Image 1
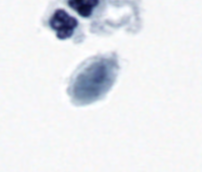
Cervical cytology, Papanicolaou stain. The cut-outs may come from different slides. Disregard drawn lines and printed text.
The finding here is Trichomonas vaginalis.
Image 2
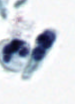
Neutrophil(s).
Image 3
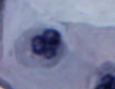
Read as neutrophil(s).
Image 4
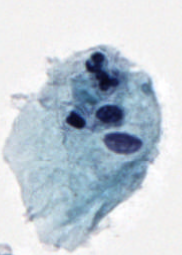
Read as intermediate squamous cell(s).
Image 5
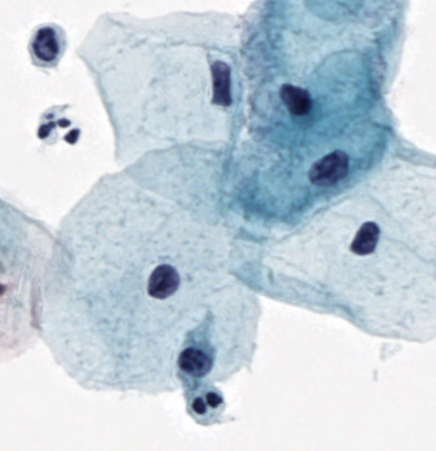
Seen here: intermediate squamous cell(s) (category: normal cellular component).
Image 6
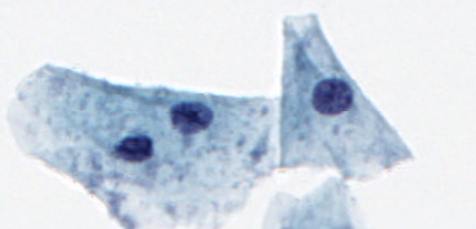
The finding here is intermediate squamous cell(s).